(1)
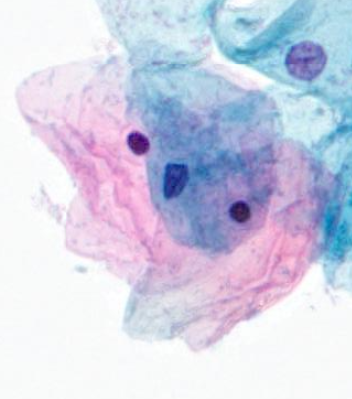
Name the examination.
Papanicolaou-stained cervical cytology.
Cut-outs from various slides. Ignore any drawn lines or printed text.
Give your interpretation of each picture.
Interpretation: superficial squamous cell(s).
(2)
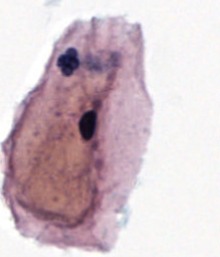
The finding here is superficial squamous cell(s).
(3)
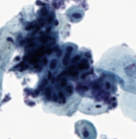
Atypical squamous cells, cannot exclude HSIL (ASC-H).
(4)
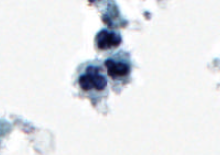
Read as polymorphonuclear neutrophil(s).
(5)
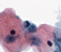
Trichomonas vaginalis.
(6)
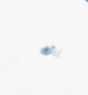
This shows Trichomonas vaginalis.
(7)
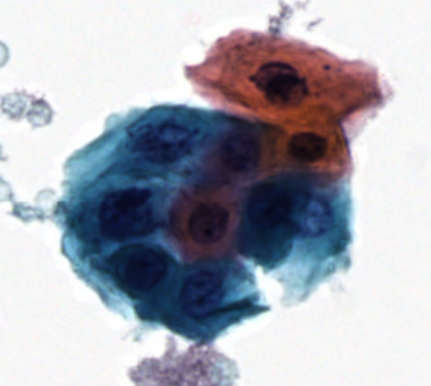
Atypical squamous cells, cannot exclude HSIL (ASC-H).
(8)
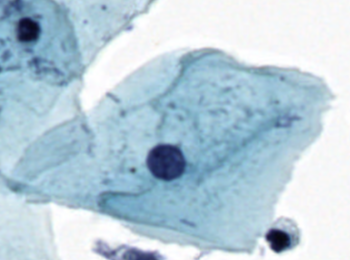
Intermediate squamous cell(s). Category: normal cellular component.